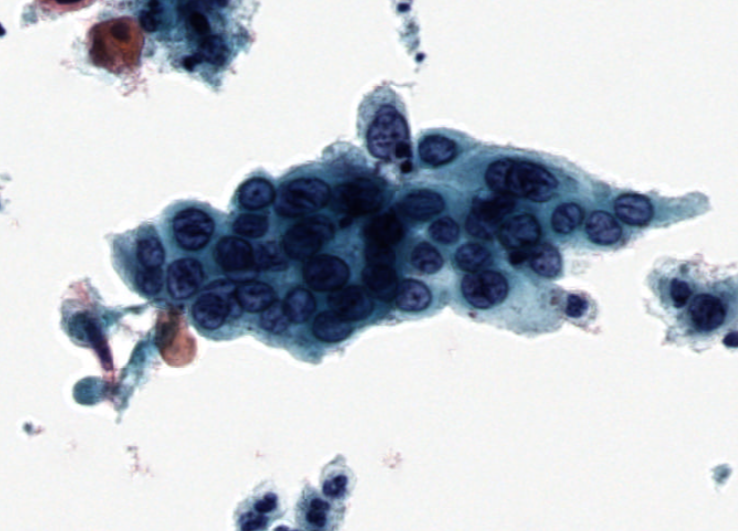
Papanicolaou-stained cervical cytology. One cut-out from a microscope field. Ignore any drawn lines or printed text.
HSIL. Category: epithelial cell abnormality, squamous.